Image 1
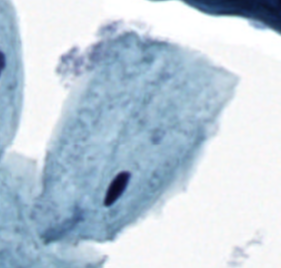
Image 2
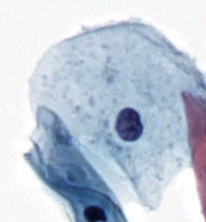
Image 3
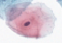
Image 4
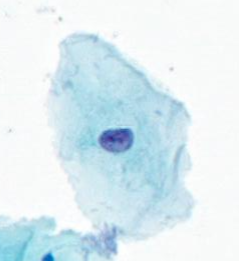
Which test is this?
Cervical cytology, Papanicolaou stain.
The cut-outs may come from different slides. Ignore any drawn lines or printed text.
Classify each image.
Image 1: shift in flora suggestive of bacterial vaginosis
Image 2: intermediate squamous cell(s)
Image 3: superficial squamous cell(s)
Image 4: intermediate squamous cell(s)